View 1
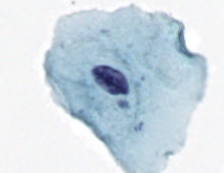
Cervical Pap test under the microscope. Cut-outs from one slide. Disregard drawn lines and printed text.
Intermediate squamous cell(s). Category: normal cellular component.
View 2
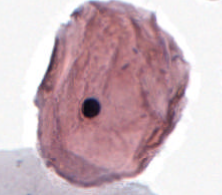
Superficial squamous cell(s). Category: normal cellular component.